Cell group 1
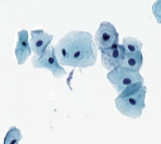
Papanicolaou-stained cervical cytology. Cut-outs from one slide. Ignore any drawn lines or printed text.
Superficial squamous cell(s).
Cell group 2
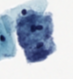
Seen here: Gardnerella vaginalis (shift in flora suggestive of bacterial vaginosis) (category: organism).
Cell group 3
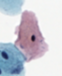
Seen here: superficial squamous cell(s) (category: normal cellular component).
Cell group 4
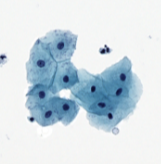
Seen here: superficial squamous cell(s) (category: normal cellular component).
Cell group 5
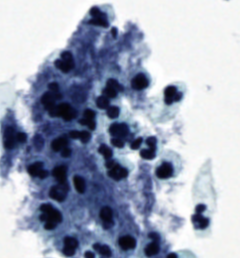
Read as neutrophil(s).
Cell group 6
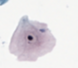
The finding here is superficial squamous cell(s).
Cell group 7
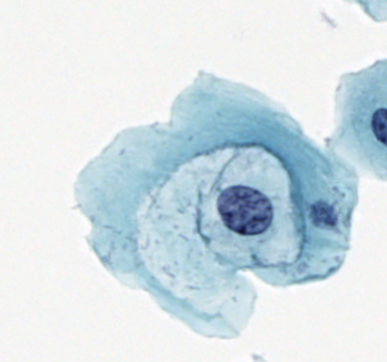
Interpretation: intermediate squamous cell(s).
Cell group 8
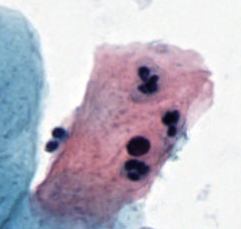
Seen here: superficial squamous cell(s) (category: normal cellular component).